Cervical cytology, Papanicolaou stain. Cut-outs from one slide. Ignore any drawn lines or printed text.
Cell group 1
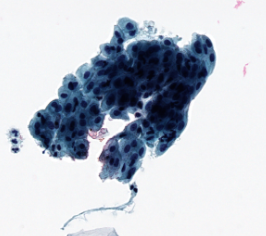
Seen here: squamous metaplasia (category: non-neoplastic finding).
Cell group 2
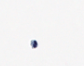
The finding here is polymorphonuclear neutrophil(s).
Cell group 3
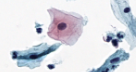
Keratotic change.
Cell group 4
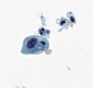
This shows squamous metaplasia.
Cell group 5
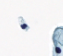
The finding here is polymorphonuclear neutrophil(s).